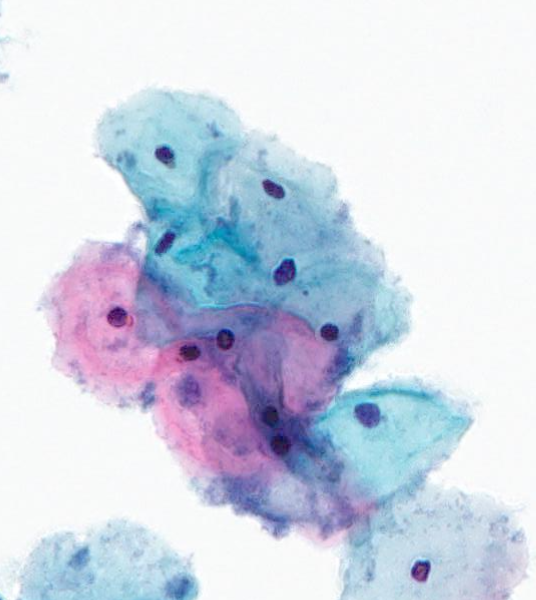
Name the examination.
Papanicolaou-stained cervical cytology.
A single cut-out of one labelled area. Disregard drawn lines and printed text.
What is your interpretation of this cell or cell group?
Read as superficial squamous cell(s).